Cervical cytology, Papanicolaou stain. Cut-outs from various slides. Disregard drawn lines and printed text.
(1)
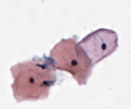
This shows superficial squamous cell(s).
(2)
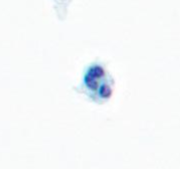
Polymorphonuclear neutrophil(s).